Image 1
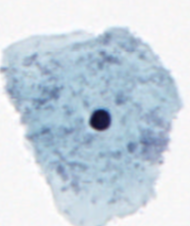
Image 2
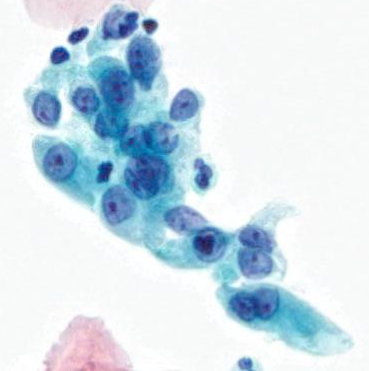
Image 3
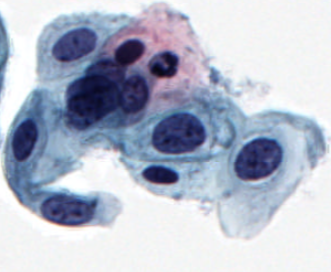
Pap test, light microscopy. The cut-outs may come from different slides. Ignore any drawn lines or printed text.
Image 1: superficial squamous cell(s)
Image 2: HSIL
Image 3: HSIL